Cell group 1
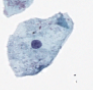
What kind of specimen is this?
Pap test, light microscopy.
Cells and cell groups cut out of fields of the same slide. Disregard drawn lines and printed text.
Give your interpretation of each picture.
Seen here: intermediate squamous cell(s) (category: normal cellular component).
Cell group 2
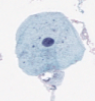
Intermediate squamous cell(s).
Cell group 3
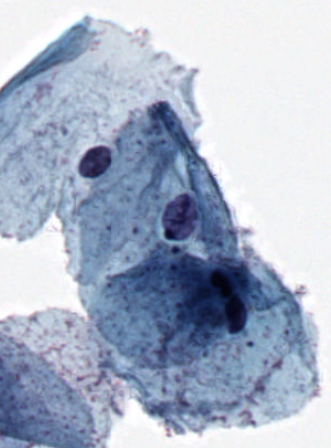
Read as intermediate squamous cell(s).